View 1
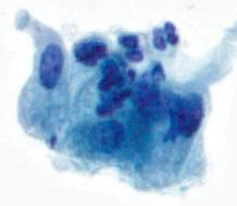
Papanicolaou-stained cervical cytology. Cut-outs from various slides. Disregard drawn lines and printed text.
{"finding": "endocervical cell(s)", "category": "normal cellular component"}
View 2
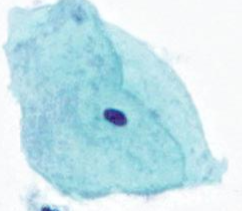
{"finding": "superficial squamous cell(s)", "category": "normal cellular component"}